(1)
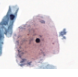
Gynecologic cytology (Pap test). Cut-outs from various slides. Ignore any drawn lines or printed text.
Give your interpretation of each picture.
Superficial squamous cell(s).
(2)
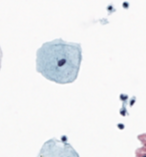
Interpretation: intermediate squamous cell(s).
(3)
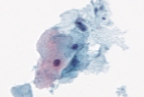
This shows Gardnerella vaginalis.
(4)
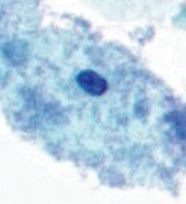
The finding here is Gardnerella vaginalis.
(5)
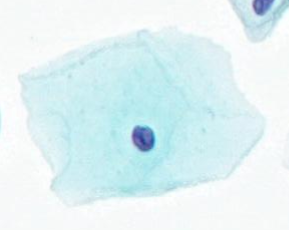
Intermediate squamous cell(s). Category: normal cellular component.
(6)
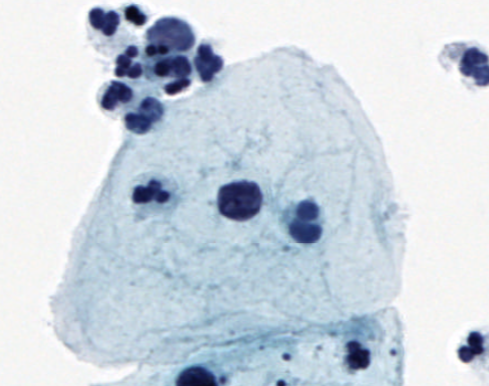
Intermediate squamous cell(s). Category: normal cellular component.